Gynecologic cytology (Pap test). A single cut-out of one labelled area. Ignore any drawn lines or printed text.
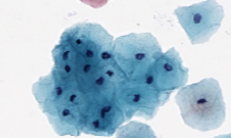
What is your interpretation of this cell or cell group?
The finding here is intermediate squamous cell(s).